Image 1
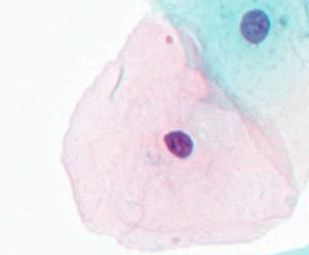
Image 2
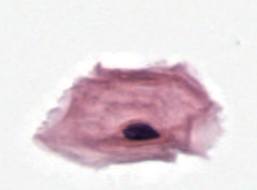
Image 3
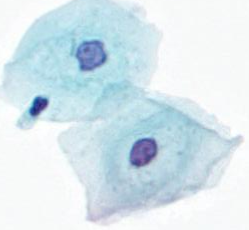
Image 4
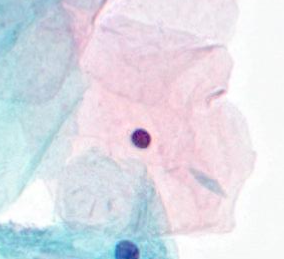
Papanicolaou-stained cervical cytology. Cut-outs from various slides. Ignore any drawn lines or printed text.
Image 1: superficial squamous cell(s)
Image 2: superficial squamous cell(s)
Image 3: intermediate squamous cell(s)
Image 4: superficial squamous cell(s)